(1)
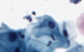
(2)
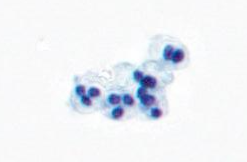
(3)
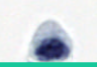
Papanicolaou-stained cervical cytology.
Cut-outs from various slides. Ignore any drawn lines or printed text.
Image 1: intermediate squamous cell(s)
Image 2: polymorphonuclear neutrophil(s)
Image 3: lymphocyte(s)